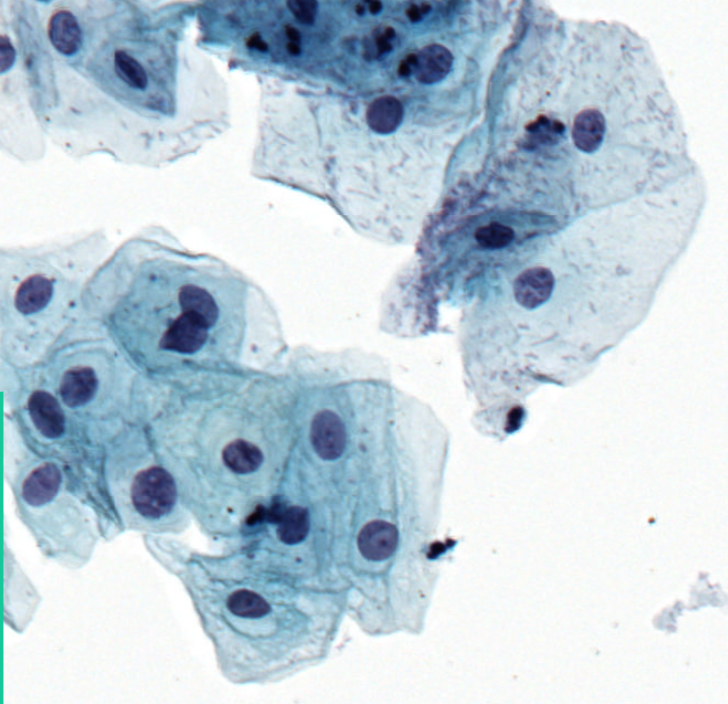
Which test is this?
Pap test, light microscopy.
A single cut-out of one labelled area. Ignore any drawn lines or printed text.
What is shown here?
The finding here is intermediate squamous cell(s).